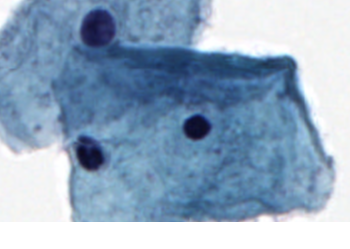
Papanicolaou-stained cervical cytology.
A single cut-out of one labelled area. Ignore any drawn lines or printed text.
Superficial squamous cell(s). Category: normal cellular component.